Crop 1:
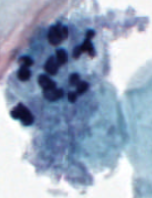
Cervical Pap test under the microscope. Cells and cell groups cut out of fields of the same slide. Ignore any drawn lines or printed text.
Finding: neutrophil(s)
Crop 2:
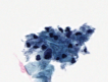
Finding: neutrophil(s)
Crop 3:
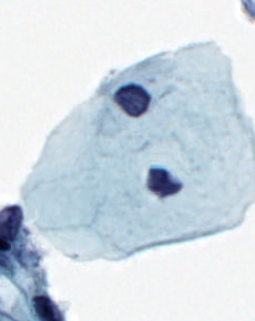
Finding: intermediate squamous cell(s)
Category: normal cellular component